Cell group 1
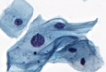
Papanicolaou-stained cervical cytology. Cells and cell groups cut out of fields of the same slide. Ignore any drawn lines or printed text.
ASC-US.
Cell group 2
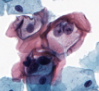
Interpretation: low-grade squamous intraepithelial lesion (LSIL).
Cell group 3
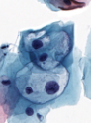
Low-grade squamous intraepithelial lesion (LSIL). Category: epithelial cell abnormality, squamous.
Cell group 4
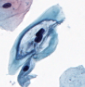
This shows low-grade squamous intraepithelial lesion (LSIL).
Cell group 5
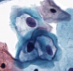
Interpretation: low-grade squamous intraepithelial lesion (LSIL).